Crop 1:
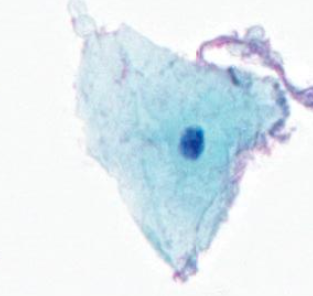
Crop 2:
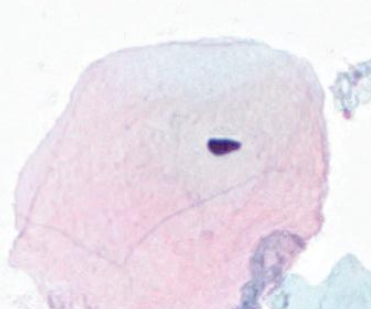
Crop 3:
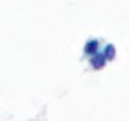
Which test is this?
Cervical Pap test under the microscope.
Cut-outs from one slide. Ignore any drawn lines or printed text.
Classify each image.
Crop 1: superficial squamous cell(s)
Crop 2: superficial squamous cell(s)
Crop 3: neutrophil(s)